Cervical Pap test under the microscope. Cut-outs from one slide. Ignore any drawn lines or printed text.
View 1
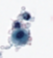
Interpretation: parabasal cell(s).
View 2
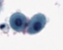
The finding here is parabasal cell(s).